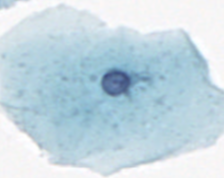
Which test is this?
Papanicolaou-stained cervical cytology.
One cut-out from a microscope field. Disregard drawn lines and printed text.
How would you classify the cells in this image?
Seen here: intermediate squamous cell(s) (category: normal cellular component).